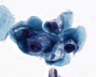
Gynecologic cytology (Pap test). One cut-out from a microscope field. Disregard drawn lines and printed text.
{"finding": "LSIL", "category": "epithelial cell abnormality, squamous"}